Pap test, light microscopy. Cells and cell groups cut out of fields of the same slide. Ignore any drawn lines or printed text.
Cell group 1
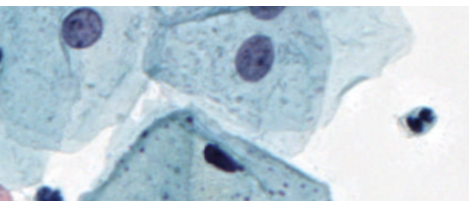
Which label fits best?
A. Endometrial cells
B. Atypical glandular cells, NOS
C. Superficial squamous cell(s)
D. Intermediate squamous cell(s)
D. Intermediate squamous cell(s)
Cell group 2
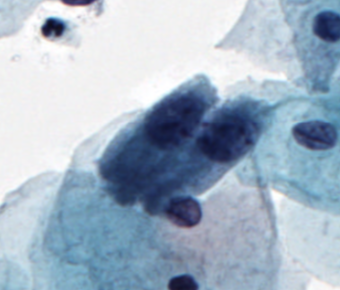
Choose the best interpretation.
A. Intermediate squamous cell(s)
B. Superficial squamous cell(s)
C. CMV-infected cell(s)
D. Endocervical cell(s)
D. Endocervical cell(s)
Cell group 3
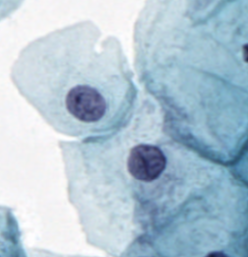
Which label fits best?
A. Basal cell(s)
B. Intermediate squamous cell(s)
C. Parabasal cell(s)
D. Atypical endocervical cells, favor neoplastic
B. Intermediate squamous cell(s)